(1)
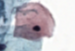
Papanicolaou-stained cervical cytology.
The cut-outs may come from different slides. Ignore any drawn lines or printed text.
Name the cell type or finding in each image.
Superficial squamous cell(s). Category: normal cellular component.
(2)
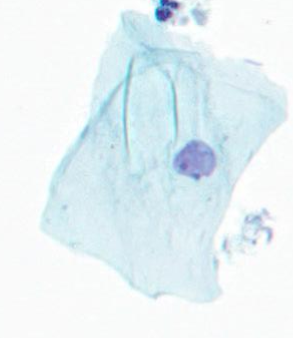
Intermediate squamous cell(s).
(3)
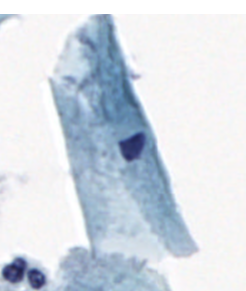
Interpretation: superficial squamous cell(s).
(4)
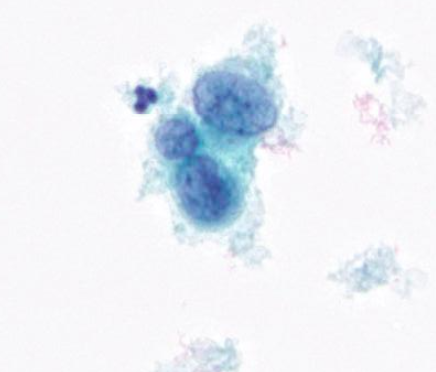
The finding here is endocervical adenocarcinoma.
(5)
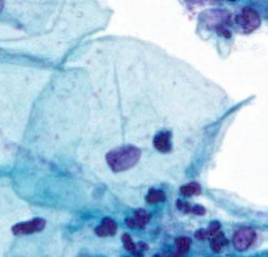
The finding here is intermediate squamous cell(s).